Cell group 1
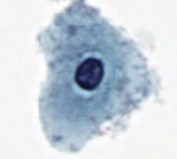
Gynecologic cytology (Pap test).
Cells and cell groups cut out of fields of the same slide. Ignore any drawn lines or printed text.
Finding: shift in flora suggestive of bacterial vaginosis
Category: organism
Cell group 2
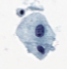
Finding: squamous cell(s) with repair
Category: non-neoplastic finding
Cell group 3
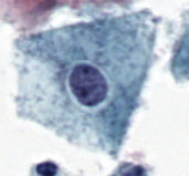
Finding: shift in flora suggestive of bacterial vaginosis
Category: organism
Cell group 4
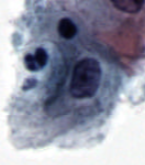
Finding: intermediate squamous cell(s)
Category: normal cellular component
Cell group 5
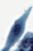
Finding: squamous metaplasia
Category: non-neoplastic finding
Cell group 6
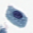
Finding: squamous metaplasia
Category: non-neoplastic finding